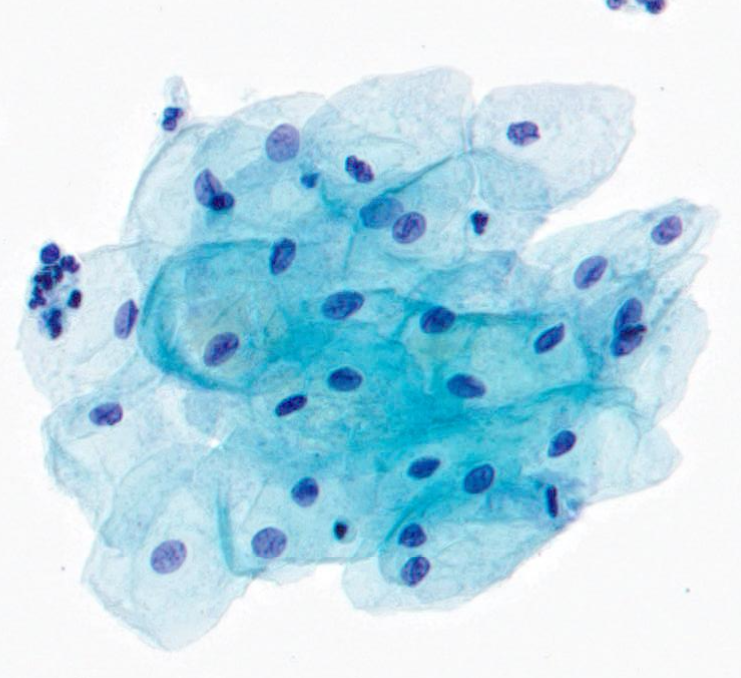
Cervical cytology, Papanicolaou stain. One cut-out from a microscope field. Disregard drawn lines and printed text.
{"finding": "intermediate squamous cell(s)", "category": "normal cellular component"}